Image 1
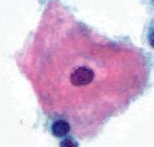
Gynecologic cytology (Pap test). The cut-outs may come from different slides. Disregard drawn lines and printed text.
Seen here: Gardnerella vaginalis (category: organism).
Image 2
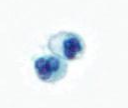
Polymorphonuclear neutrophil(s).
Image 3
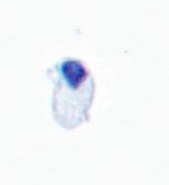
Interpretation: histiocyte(s).